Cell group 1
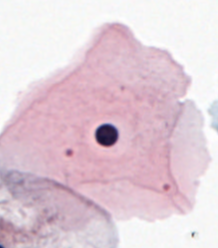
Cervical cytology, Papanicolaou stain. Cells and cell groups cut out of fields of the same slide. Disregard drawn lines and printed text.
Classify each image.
Seen here: superficial squamous cell(s) (category: normal cellular component).
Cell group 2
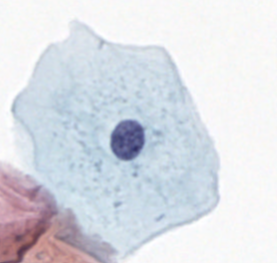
Interpretation: intermediate squamous cell(s).
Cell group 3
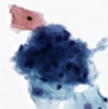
Interpretation: atypical squamous cells of undetermined significance (ASC-US).